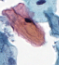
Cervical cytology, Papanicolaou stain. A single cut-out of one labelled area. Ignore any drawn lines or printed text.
The finding here is superficial squamous cell(s).